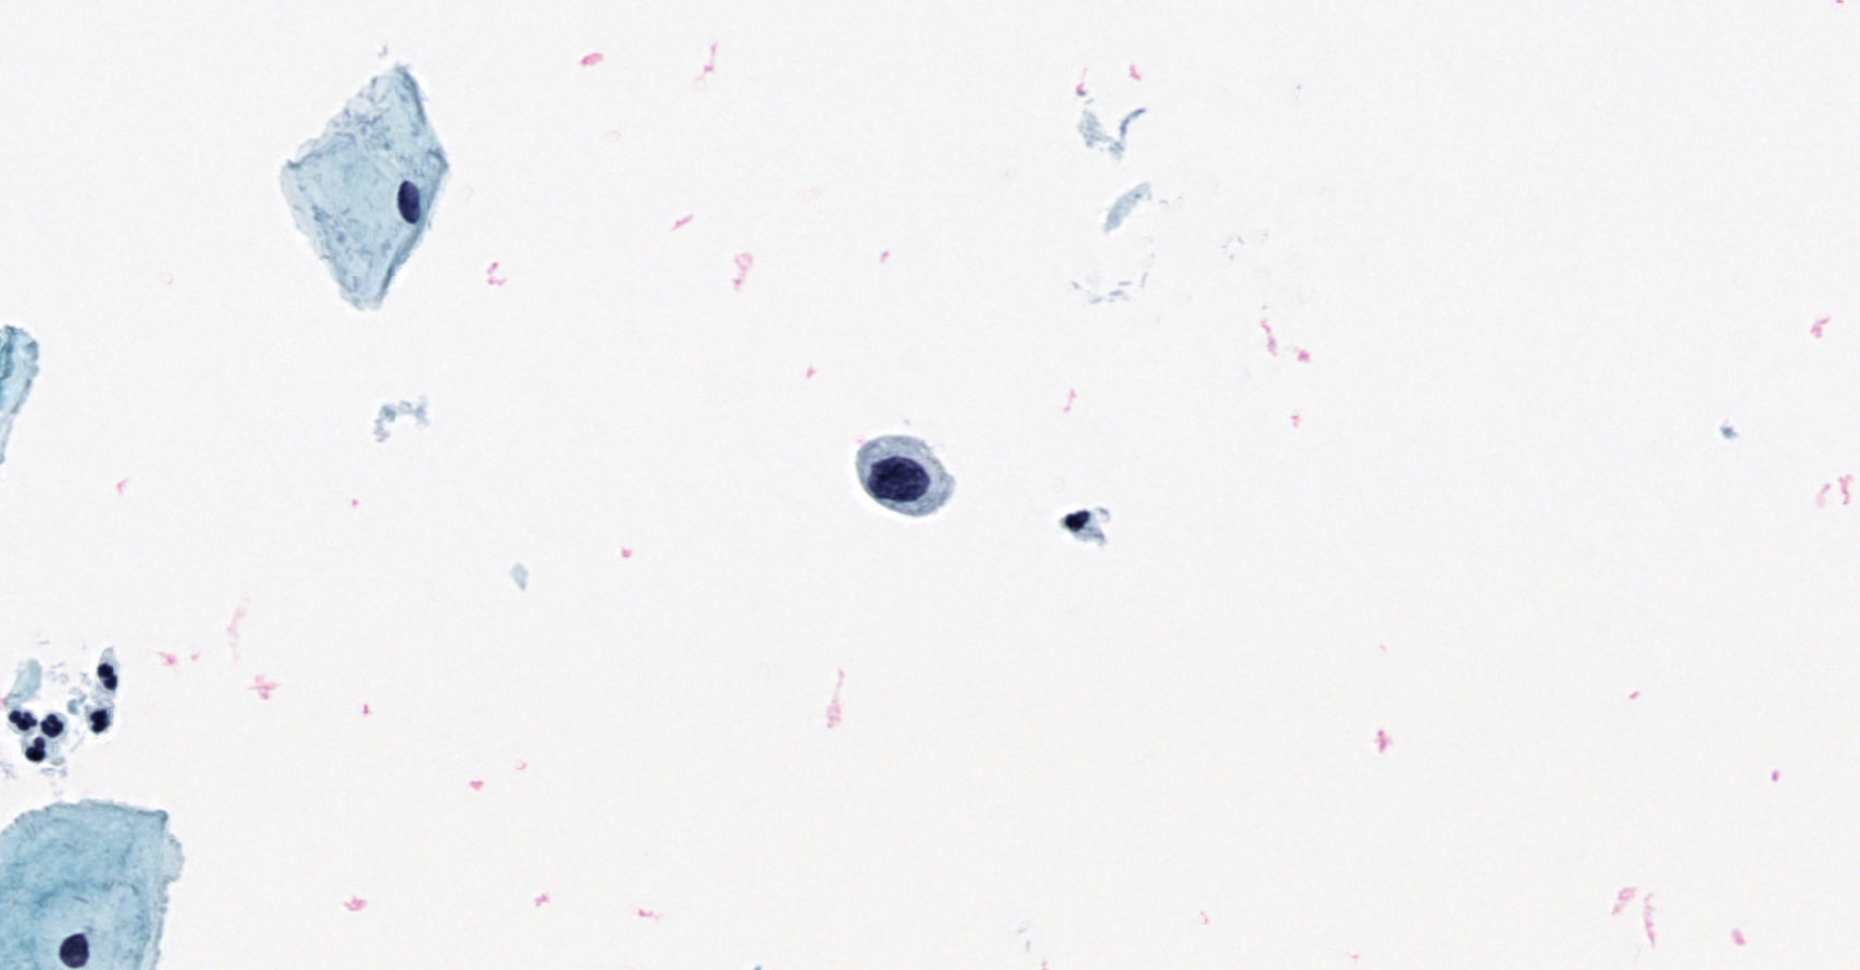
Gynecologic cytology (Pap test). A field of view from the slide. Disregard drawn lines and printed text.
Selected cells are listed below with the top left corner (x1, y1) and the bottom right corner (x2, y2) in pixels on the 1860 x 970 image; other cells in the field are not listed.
1. Intermediate squamous cell(s): x1=172, y1=47, x2=590, y2=359
2. ASC-H: x1=822, y1=410, x2=977, y2=534